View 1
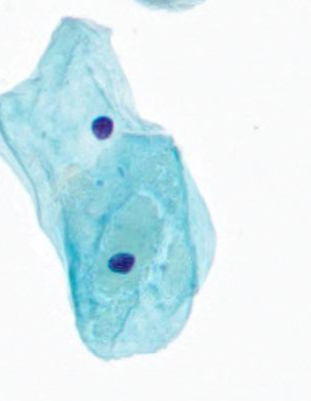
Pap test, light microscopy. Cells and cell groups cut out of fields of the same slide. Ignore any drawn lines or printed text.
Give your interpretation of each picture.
The finding here is superficial squamous cell(s).
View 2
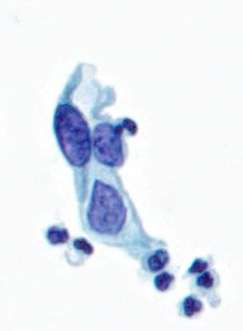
Read as LSIL.
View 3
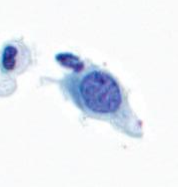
This shows ASC-H.
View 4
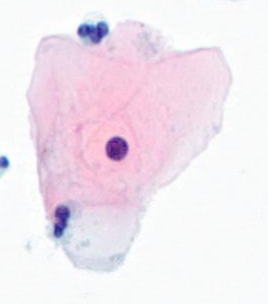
Interpretation: superficial squamous cell(s).
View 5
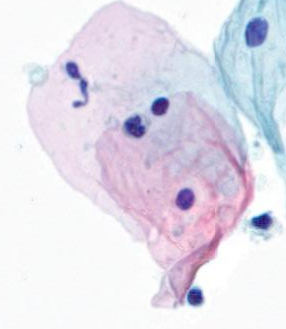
Superficial squamous cell(s). Category: normal cellular component.